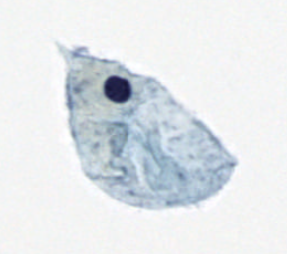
Pap test, light microscopy.
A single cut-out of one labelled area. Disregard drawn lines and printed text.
{"finding": "intermediate squamous cell(s)", "category": "normal cellular component"}